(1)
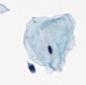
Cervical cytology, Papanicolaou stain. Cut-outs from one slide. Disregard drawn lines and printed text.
Superficial squamous cell(s). Category: normal cellular component.
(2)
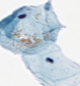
Seen here: superficial squamous cell(s) (category: normal cellular component).
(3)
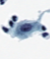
Interpretation: squamous metaplasia.
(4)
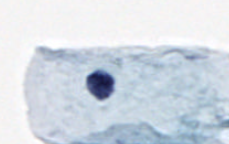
Read as superficial squamous cell(s).
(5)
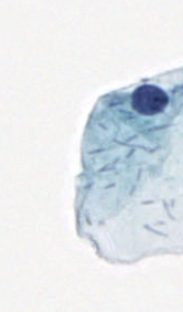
Intermediate squamous cell(s).
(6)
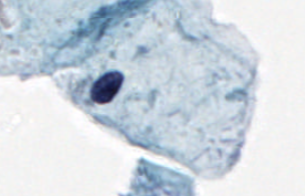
Superficial squamous cell(s).